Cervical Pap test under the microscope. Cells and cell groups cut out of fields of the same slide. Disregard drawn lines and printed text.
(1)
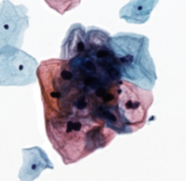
Finding: low-grade squamous intraepithelial lesion (LSIL)
Category: epithelial cell abnormality, squamous
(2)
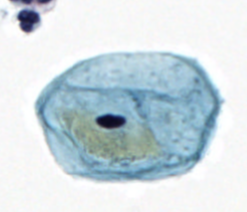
Finding: superficial squamous cell(s)
Category: normal cellular component
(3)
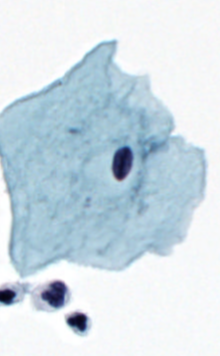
Finding: intermediate squamous cell(s)
Category: normal cellular component
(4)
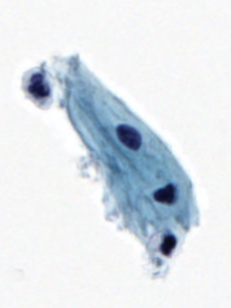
Finding: superficial squamous cell(s)
Category: normal cellular component
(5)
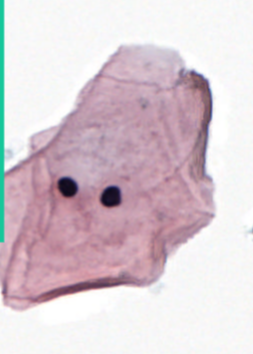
Finding: superficial squamous cell(s)
Category: normal cellular component
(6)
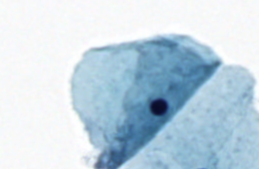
Finding: superficial squamous cell(s)
Category: normal cellular component